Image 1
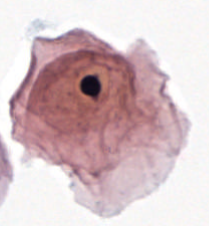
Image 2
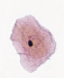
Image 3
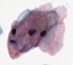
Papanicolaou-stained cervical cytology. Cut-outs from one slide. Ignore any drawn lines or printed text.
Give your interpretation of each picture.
Image 1: superficial squamous cell(s)
Image 2: superficial squamous cell(s)
Image 3: superficial squamous cell(s)